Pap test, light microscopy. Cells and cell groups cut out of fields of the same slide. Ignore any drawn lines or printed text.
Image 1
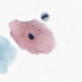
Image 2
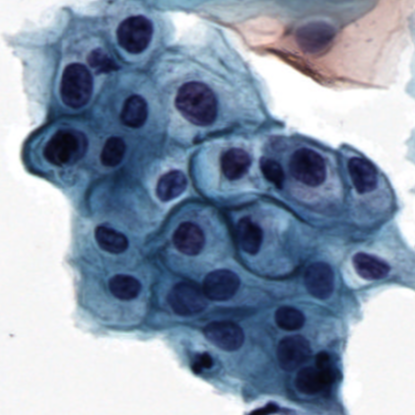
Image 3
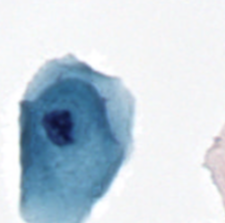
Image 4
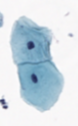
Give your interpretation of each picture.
Image 1: superficial squamous cell(s)
Image 2: LSIL
Image 3: intermediate squamous cell(s)
Image 4: intermediate squamous cell(s)